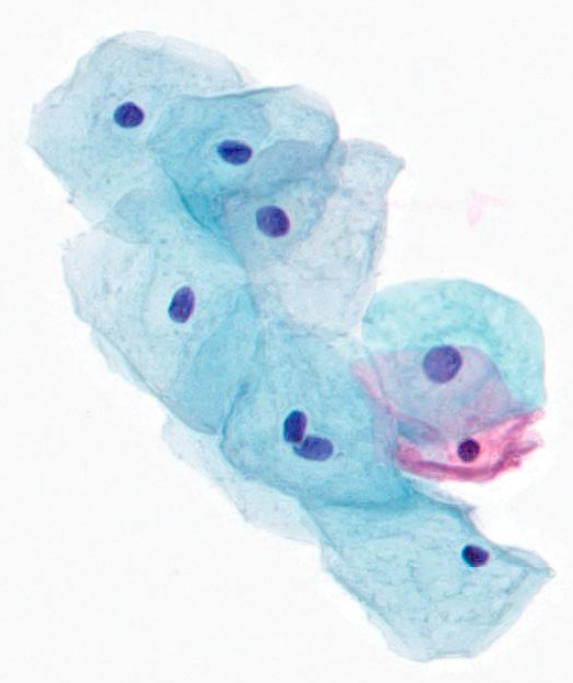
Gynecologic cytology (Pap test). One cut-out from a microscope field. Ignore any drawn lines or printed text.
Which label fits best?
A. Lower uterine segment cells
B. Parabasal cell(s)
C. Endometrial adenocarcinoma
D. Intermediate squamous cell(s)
D. Intermediate squamous cell(s)